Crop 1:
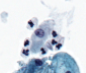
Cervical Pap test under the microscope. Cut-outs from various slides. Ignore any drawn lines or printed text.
This shows polymorphonuclear neutrophil(s).
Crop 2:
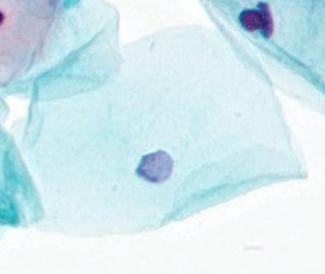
Seen here: intermediate squamous cell(s) (category: normal cellular component).
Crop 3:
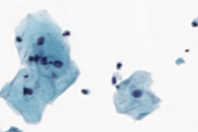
The finding here is intermediate squamous cell(s).
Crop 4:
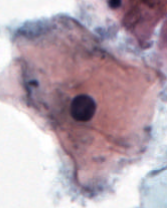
This shows superficial squamous cell(s).
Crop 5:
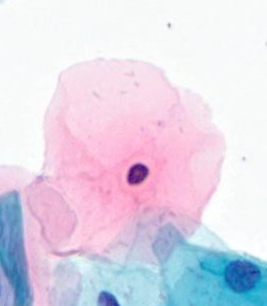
This shows superficial squamous cell(s).
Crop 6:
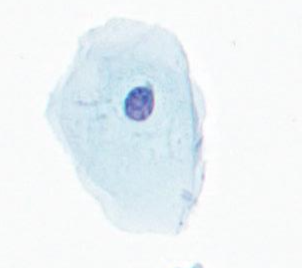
Interpretation: intermediate squamous cell(s).
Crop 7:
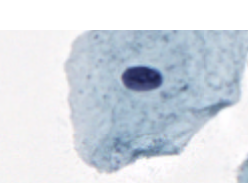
Interpretation: intermediate squamous cell(s).
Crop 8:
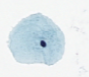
Superficial squamous cell(s).